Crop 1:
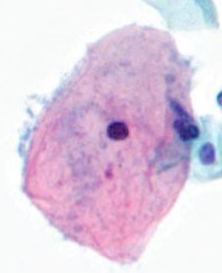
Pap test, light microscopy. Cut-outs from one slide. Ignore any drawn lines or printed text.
Interpretation: superficial squamous cell(s).
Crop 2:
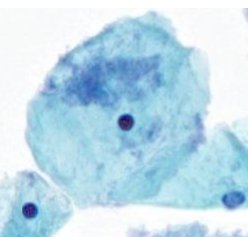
This shows superficial squamous cell(s).
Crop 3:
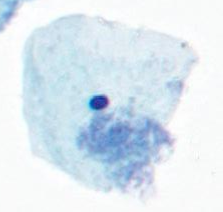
Interpretation: intermediate squamous cell(s).
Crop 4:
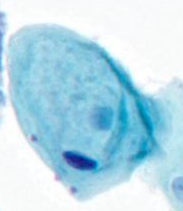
This shows intermediate squamous cell(s).
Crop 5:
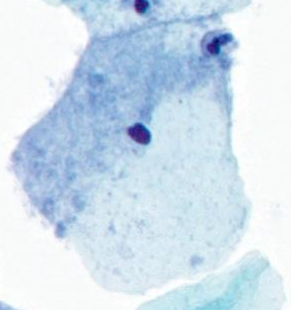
Gardnerella vaginalis. Category: organism.